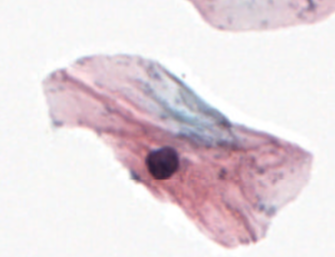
Cervical cytology, Papanicolaou stain.
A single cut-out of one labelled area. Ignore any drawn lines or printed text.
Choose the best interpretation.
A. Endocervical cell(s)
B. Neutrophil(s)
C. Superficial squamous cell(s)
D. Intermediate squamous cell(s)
C. Superficial squamous cell(s)